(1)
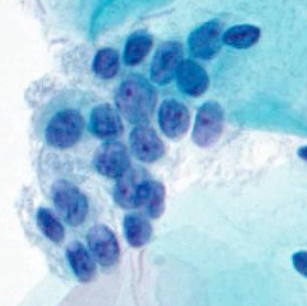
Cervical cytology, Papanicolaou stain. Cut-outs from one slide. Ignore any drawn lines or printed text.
Seen here: endocervical cell(s) (category: normal cellular component).
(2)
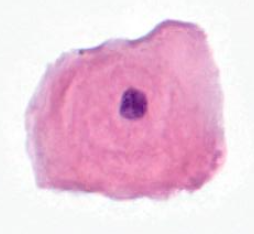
Interpretation: superficial squamous cell(s).
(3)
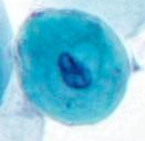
Squamous metaplasia.